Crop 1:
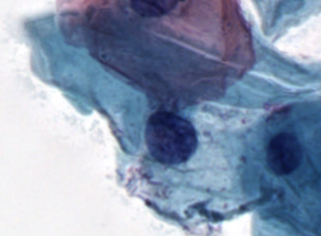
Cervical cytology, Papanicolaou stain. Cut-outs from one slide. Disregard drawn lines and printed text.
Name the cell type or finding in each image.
Interpretation: intermediate squamous cell(s).
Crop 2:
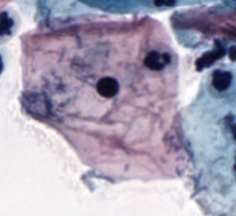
Interpretation: superficial squamous cell(s).
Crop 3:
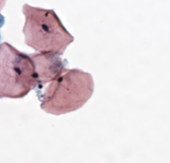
This shows superficial squamous cell(s).
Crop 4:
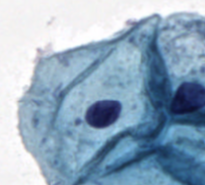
Interpretation: intermediate squamous cell(s).
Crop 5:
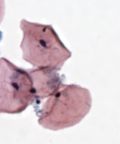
Superficial squamous cell(s). Category: normal cellular component.